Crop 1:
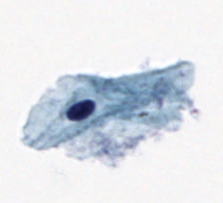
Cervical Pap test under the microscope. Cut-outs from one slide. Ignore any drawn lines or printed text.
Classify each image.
Seen here: intermediate squamous cell(s) (category: normal cellular component).
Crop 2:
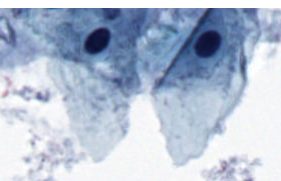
Interpretation: intermediate squamous cell(s).
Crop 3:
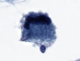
The finding here is endocervical cell(s).
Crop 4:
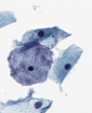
Read as Gardnerella vaginalis (shift in flora suggestive of bacterial vaginosis).
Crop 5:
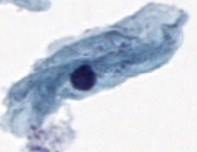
Intermediate squamous cell(s). Category: normal cellular component.
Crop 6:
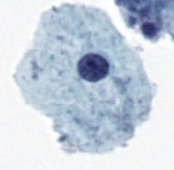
Intermediate squamous cell(s).
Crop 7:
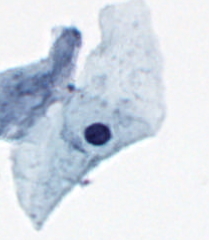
This shows intermediate squamous cell(s).
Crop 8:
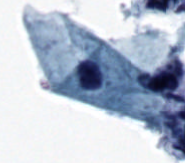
This shows Gardnerella vaginalis (shift in flora suggestive of bacterial vaginosis).